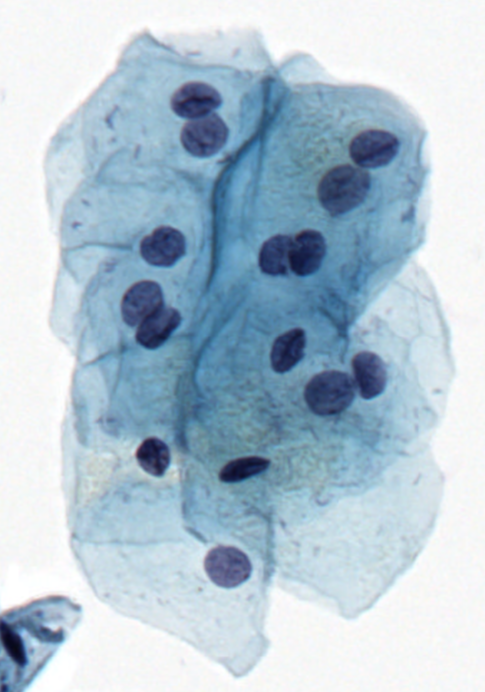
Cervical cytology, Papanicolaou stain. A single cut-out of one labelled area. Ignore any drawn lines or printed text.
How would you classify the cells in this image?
Intermediate squamous cell(s). Category: normal cellular component.